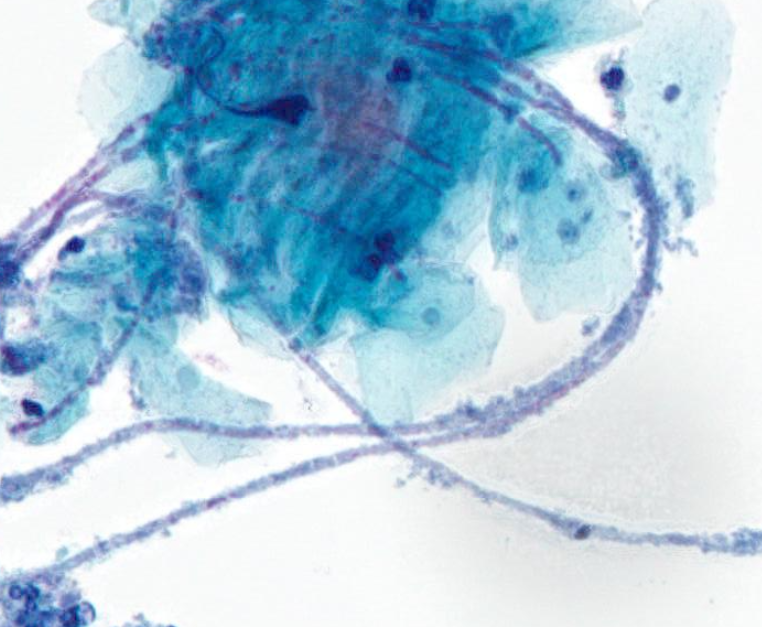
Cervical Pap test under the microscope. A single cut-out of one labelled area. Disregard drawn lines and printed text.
Seen here: Candida spp. (category: organism).